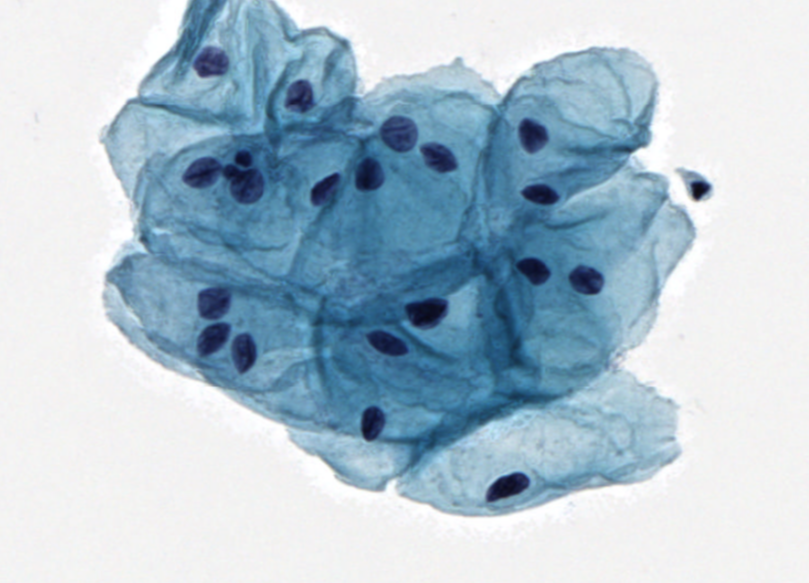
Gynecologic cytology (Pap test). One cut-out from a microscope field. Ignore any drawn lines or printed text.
Finding: intermediate squamous cell(s)
Category: normal cellular component